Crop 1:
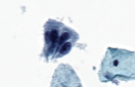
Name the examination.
Pap test, light microscopy.
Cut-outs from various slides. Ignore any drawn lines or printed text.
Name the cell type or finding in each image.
Atypical endocervical cells, not otherwise specified.
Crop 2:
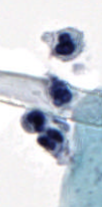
Interpretation: polymorphonuclear neutrophil(s).
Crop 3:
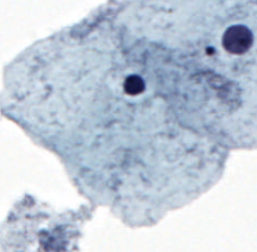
Seen here: superficial squamous cell(s) (category: normal cellular component).
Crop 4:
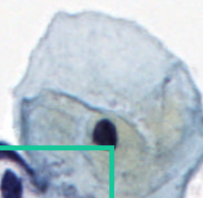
Intermediate squamous cell(s). Category: normal cellular component.